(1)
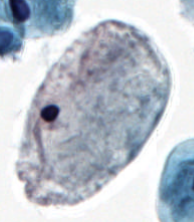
Cervical Pap test under the microscope.
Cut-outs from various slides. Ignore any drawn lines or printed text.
Read as superficial squamous cell(s).
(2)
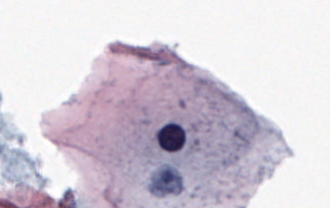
Superficial squamous cell(s).
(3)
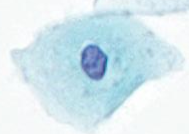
Seen here: intermediate squamous cell(s) (category: normal cellular component).
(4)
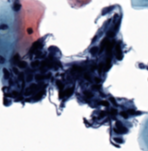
Endocervical cell(s). Category: normal cellular component.
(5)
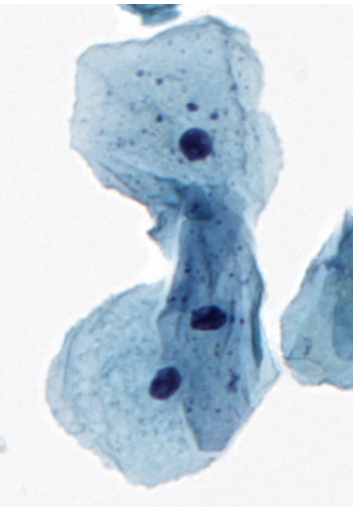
This shows intermediate squamous cell(s).